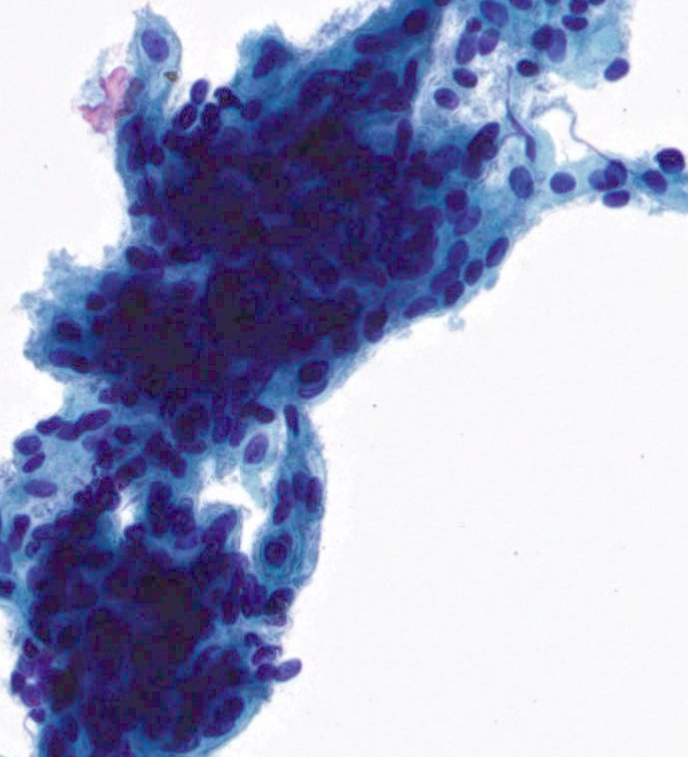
Papanicolaou-stained cervical cytology.
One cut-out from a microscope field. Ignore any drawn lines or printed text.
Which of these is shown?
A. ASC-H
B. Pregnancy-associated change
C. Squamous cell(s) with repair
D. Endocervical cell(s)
D. Endocervical cell(s)